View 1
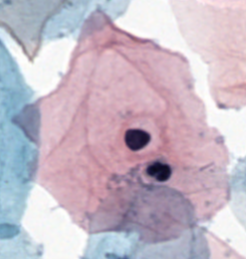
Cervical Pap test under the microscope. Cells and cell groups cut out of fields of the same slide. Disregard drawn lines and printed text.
Interpretation: superficial squamous cell(s).
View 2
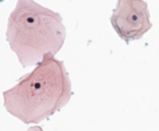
Superficial squamous cell(s). Category: normal cellular component.
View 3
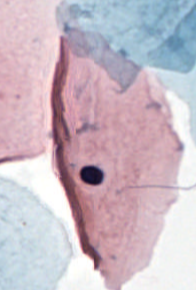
Seen here: superficial squamous cell(s) (category: normal cellular component).
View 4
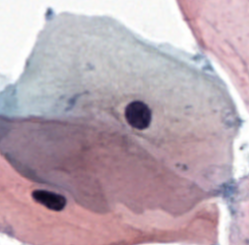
Interpretation: superficial squamous cell(s).